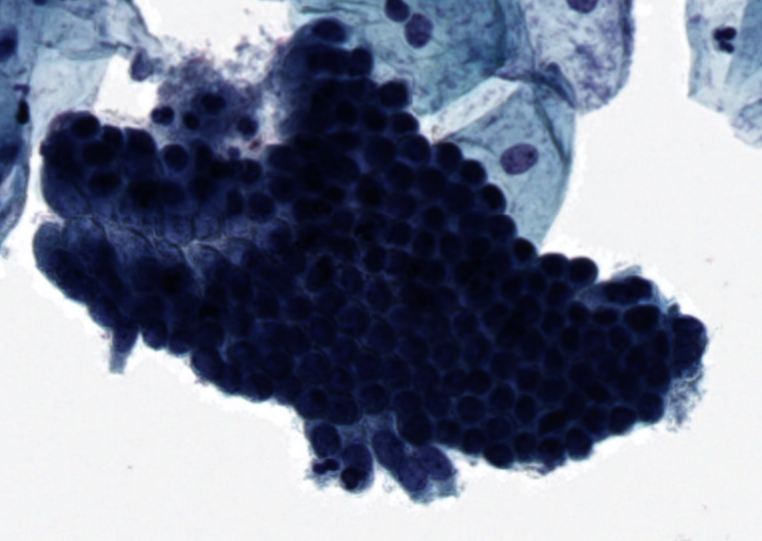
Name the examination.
Gynecologic cytology (Pap test).
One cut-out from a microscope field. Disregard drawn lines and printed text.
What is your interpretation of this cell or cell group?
This shows endocervical cell(s).